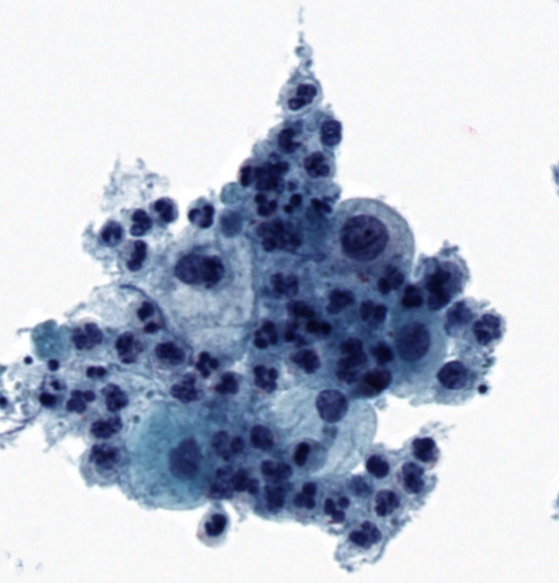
Pap test, light microscopy.
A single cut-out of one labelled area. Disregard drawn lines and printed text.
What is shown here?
This shows squamous metaplasia.